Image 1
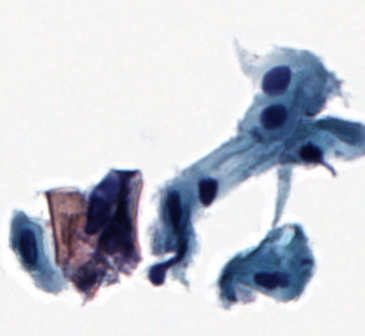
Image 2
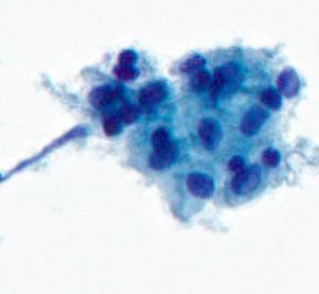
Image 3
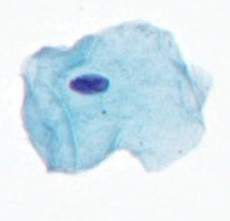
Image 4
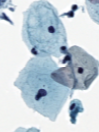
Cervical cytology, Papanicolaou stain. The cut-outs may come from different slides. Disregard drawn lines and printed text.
Image 1: squamous metaplasia
Image 2: parabasal cell(s)
Image 3: intermediate squamous cell(s)
Image 4: intermediate squamous cell(s)